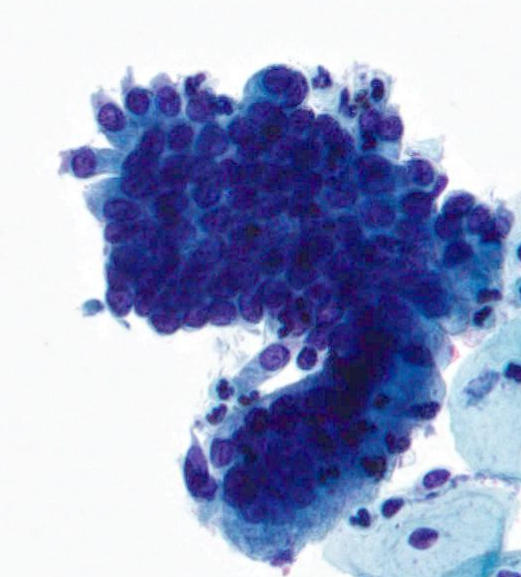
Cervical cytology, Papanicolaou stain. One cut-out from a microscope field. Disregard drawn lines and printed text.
Finding: endocervical cell(s)
Category: normal cellular component